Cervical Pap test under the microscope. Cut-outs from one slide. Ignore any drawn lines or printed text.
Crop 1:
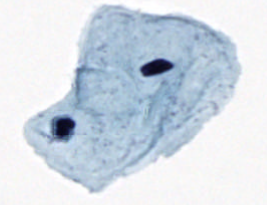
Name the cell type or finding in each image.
Read as intermediate squamous cell(s).
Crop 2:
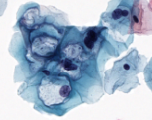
Read as LSIL.
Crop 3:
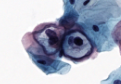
LSIL. Category: epithelial cell abnormality, squamous.
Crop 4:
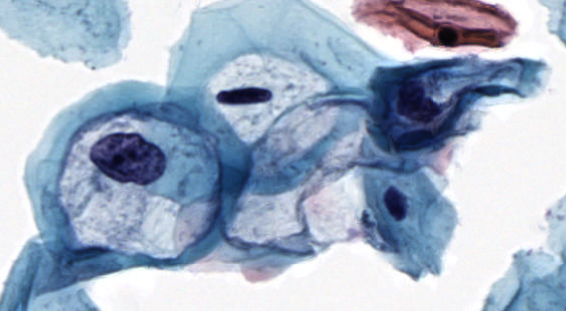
Interpretation: LSIL.
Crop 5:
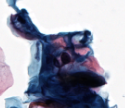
The finding here is LSIL.